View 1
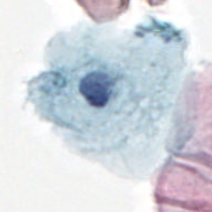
Pap test, light microscopy.
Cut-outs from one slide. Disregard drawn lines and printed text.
Finding: intermediate squamous cell(s)
Category: normal cellular component
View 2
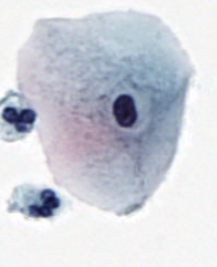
Finding: superficial squamous cell(s)
Category: normal cellular component
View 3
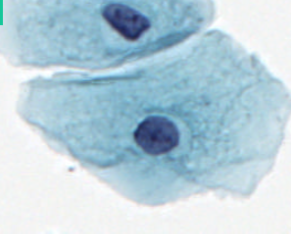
Finding: intermediate squamous cell(s)
Category: normal cellular component
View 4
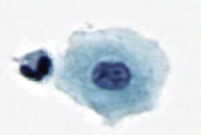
Finding: squamous metaplasia
Category: non-neoplastic finding
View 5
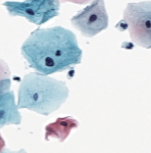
Finding: intermediate squamous cell(s)
Category: normal cellular component